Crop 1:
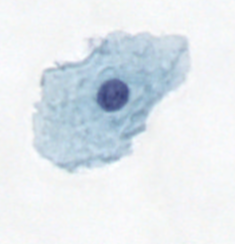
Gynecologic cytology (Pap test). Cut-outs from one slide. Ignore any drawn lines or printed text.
The finding here is intermediate squamous cell(s).
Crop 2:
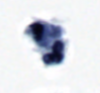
This shows polymorphonuclear neutrophil(s).
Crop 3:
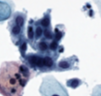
Seen here: squamous metaplasia (category: non-neoplastic finding).
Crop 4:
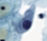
Seen here: squamous metaplasia (category: non-neoplastic finding).
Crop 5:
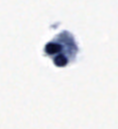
Polymorphonuclear neutrophil(s).